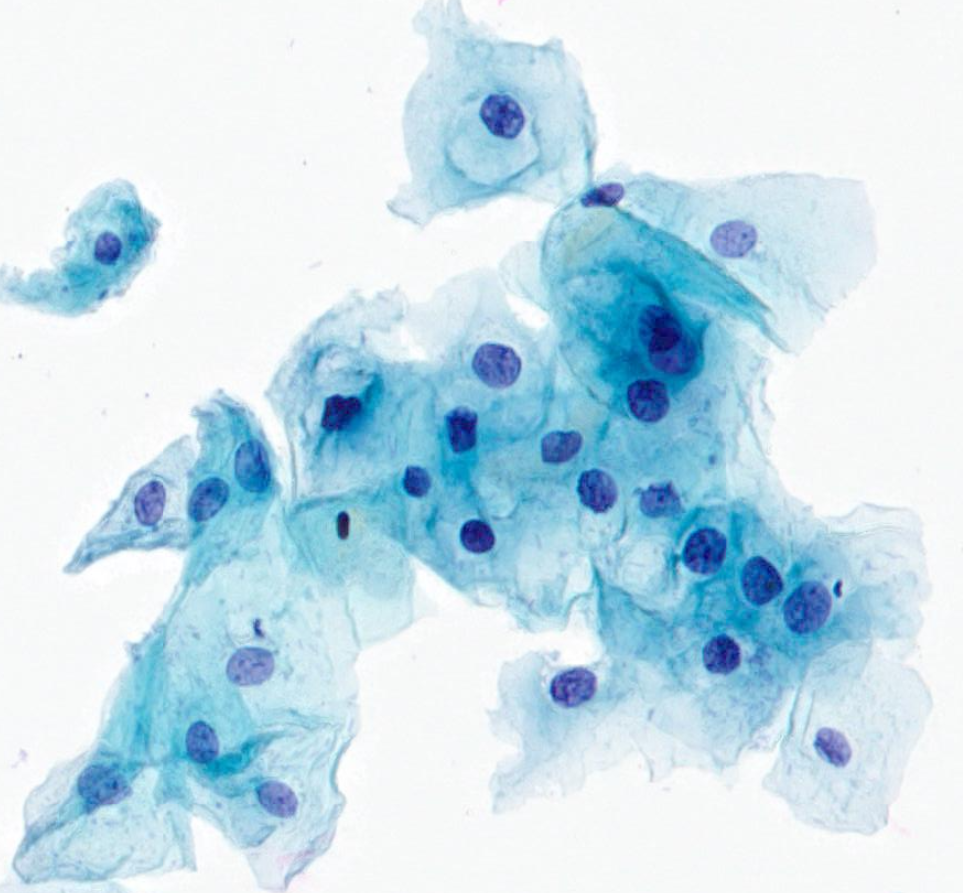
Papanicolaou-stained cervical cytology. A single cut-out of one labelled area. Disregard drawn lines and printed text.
Intermediate squamous cell(s).